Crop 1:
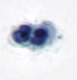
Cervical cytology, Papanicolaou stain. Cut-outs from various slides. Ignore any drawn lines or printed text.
Finding: polymorphonuclear neutrophil(s)
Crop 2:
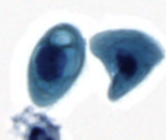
Finding: squamous metaplasia
Category: non-neoplastic finding
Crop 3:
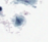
Finding: Trichomonas vaginalis
Category: organism
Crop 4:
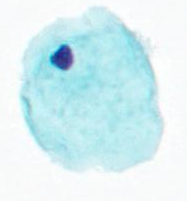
Finding: superficial squamous cell(s)
Category: normal cellular component
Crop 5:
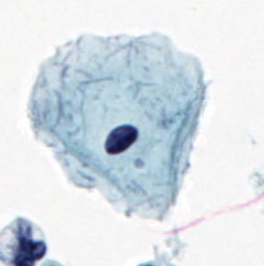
Finding: intermediate squamous cell(s)
Category: normal cellular component